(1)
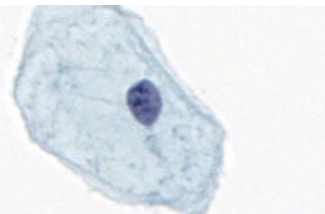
Gynecologic cytology (Pap test).
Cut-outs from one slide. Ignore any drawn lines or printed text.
Finding: intermediate squamous cell(s)
Category: normal cellular component
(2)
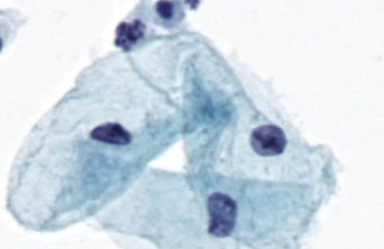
Finding: intermediate squamous cell(s)
Category: normal cellular component
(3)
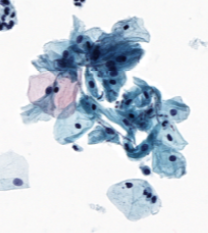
Finding: Candida spp.
Category: organism
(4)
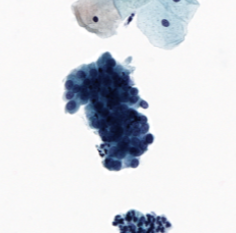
Finding: squamous metaplasia
Category: non-neoplastic finding